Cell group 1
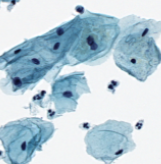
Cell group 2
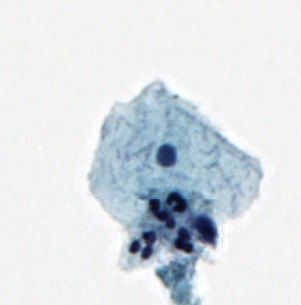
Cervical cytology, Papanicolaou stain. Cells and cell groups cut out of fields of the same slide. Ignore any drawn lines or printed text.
Cell group 1: intermediate squamous cell(s)
Cell group 2: intermediate squamous cell(s)